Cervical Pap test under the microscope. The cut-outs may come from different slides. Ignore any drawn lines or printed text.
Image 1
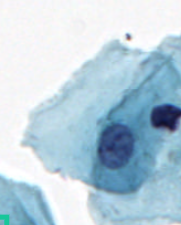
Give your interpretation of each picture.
Read as intermediate squamous cell(s).
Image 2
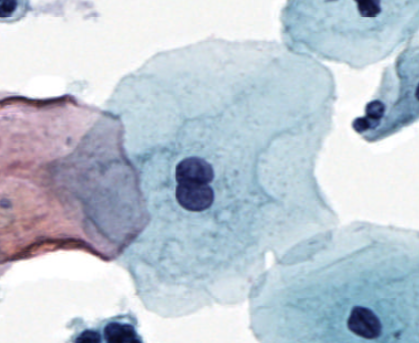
This shows intermediate squamous cell(s).
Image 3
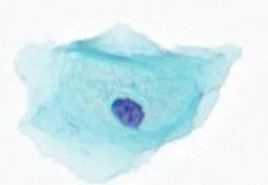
This shows intermediate squamous cell(s).